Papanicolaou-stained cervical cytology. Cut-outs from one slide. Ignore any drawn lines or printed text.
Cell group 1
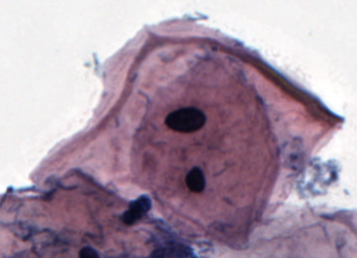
{"finding": "superficial squamous cell(s)", "category": "normal cellular component"}
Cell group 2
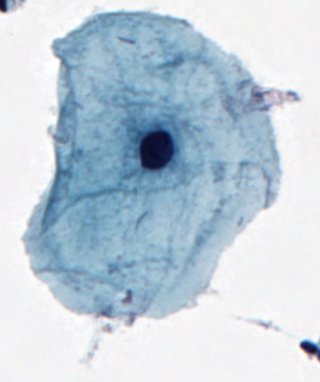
{"finding": "intermediate squamous cell(s)", "category": "normal cellular component"}
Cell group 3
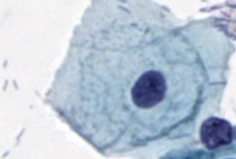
{"finding": "intermediate squamous cell(s)", "category": "normal cellular component"}
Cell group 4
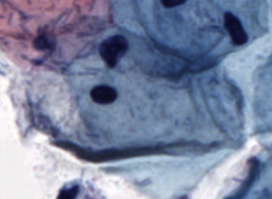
{"finding": "intermediate squamous cell(s)", "category": "normal cellular component"}
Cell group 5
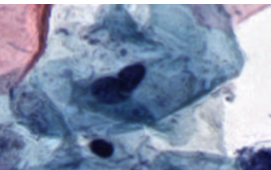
{"finding": "intermediate squamous cell(s)", "category": "normal cellular component"}